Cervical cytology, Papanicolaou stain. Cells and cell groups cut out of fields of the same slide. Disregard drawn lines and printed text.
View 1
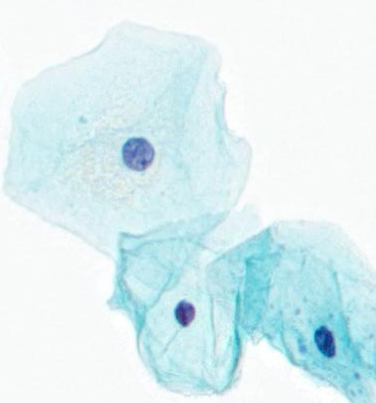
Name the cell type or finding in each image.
Intermediate squamous cell(s).
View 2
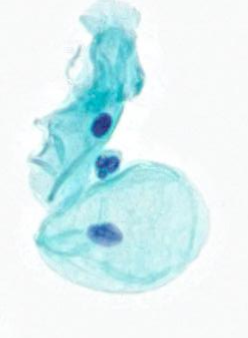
Intermediate squamous cell(s).
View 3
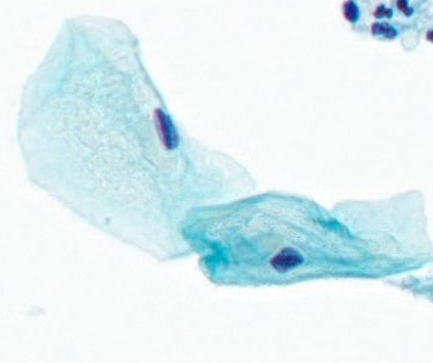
The finding here is intermediate squamous cell(s).
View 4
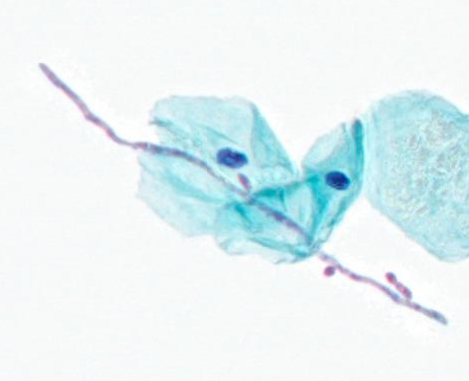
Read as Candida spp.
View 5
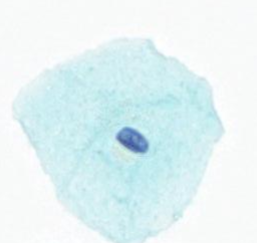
This shows intermediate squamous cell(s).